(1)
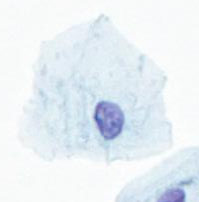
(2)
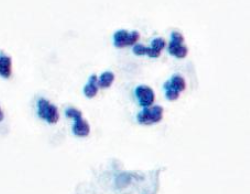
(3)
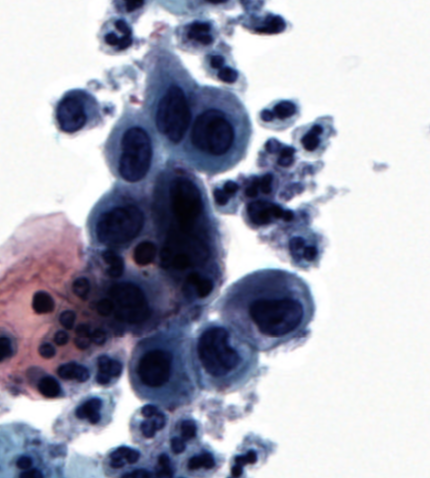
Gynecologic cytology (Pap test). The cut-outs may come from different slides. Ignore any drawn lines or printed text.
Image 1: intermediate squamous cell(s)
Image 2: neutrophil(s)
Image 3: high-grade squamous intraepithelial lesion (HSIL)